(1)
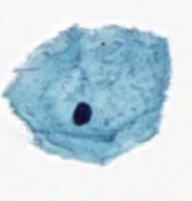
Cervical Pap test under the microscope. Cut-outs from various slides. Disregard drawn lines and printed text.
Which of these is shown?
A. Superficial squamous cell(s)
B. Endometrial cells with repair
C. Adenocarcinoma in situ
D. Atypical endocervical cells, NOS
A. Superficial squamous cell(s)
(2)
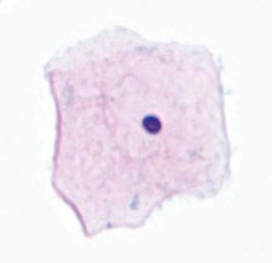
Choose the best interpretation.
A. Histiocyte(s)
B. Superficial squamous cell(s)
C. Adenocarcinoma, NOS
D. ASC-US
B. Superficial squamous cell(s)
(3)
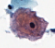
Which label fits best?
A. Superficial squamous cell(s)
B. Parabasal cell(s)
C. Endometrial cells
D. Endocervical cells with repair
A. Superficial squamous cell(s)